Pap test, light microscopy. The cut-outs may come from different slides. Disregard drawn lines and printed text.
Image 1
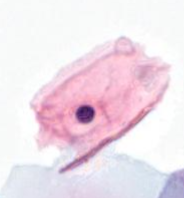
Finding: superficial squamous cell(s)
Category: normal cellular component
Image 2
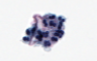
Finding: neutrophil(s)
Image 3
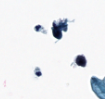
Finding: neutrophil(s)
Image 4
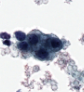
Finding: HSIL
Category: epithelial cell abnormality, squamous